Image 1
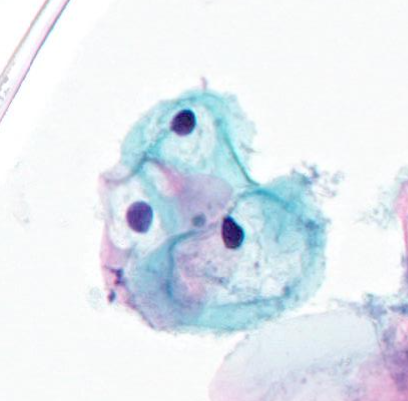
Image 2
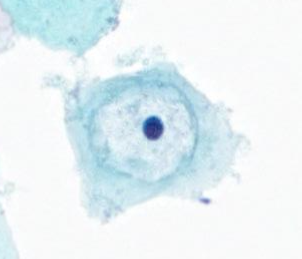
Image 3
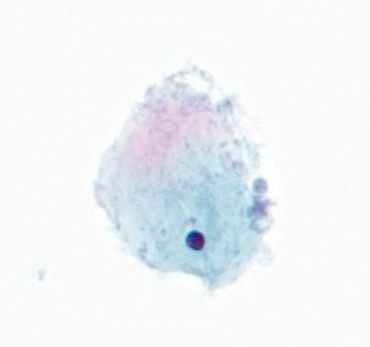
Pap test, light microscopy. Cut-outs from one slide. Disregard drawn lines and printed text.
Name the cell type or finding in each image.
Image 1: low-grade squamous intraepithelial lesion (LSIL)
Image 2: ASC-US
Image 3: superficial squamous cell(s)